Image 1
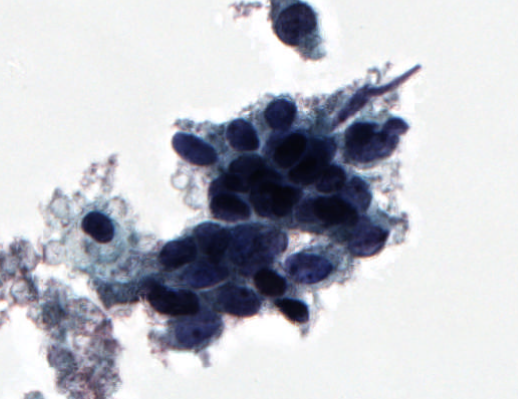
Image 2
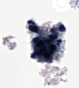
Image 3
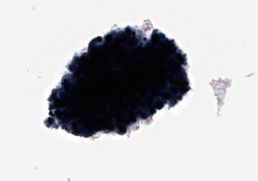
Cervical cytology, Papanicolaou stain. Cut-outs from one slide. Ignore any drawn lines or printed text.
{"image_1": "HSIL", "image_2": "HSIL", "image_3": "HSIL"}